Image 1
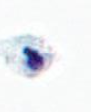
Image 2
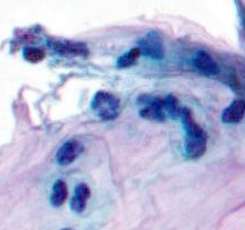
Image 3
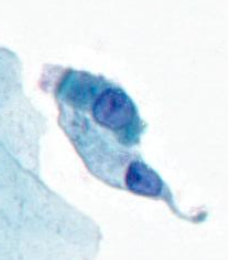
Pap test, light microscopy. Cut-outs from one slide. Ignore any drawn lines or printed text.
Image 1: polymorphonuclear neutrophil(s)
Image 2: polymorphonuclear neutrophil(s)
Image 3: endocervical glandular cell(s)